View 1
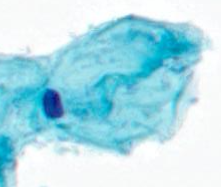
Papanicolaou-stained cervical cytology.
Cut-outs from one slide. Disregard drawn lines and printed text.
Superficial squamous cell(s). Category: normal cellular component.
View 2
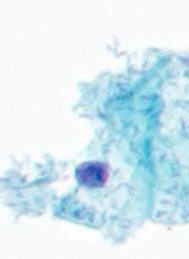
Interpretation: Gardnerella vaginalis (shift in flora suggestive of bacterial vaginosis).
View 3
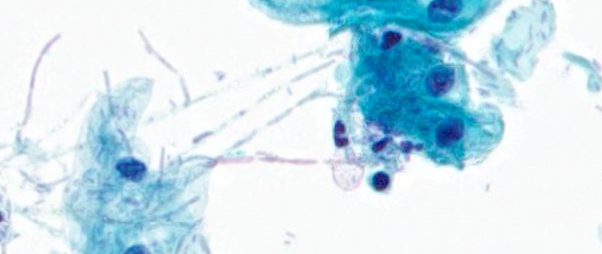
This shows fungal organisms morphologically consistent with Candida spp.
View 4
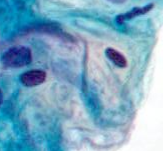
Superficial squamous cell(s). Category: normal cellular component.